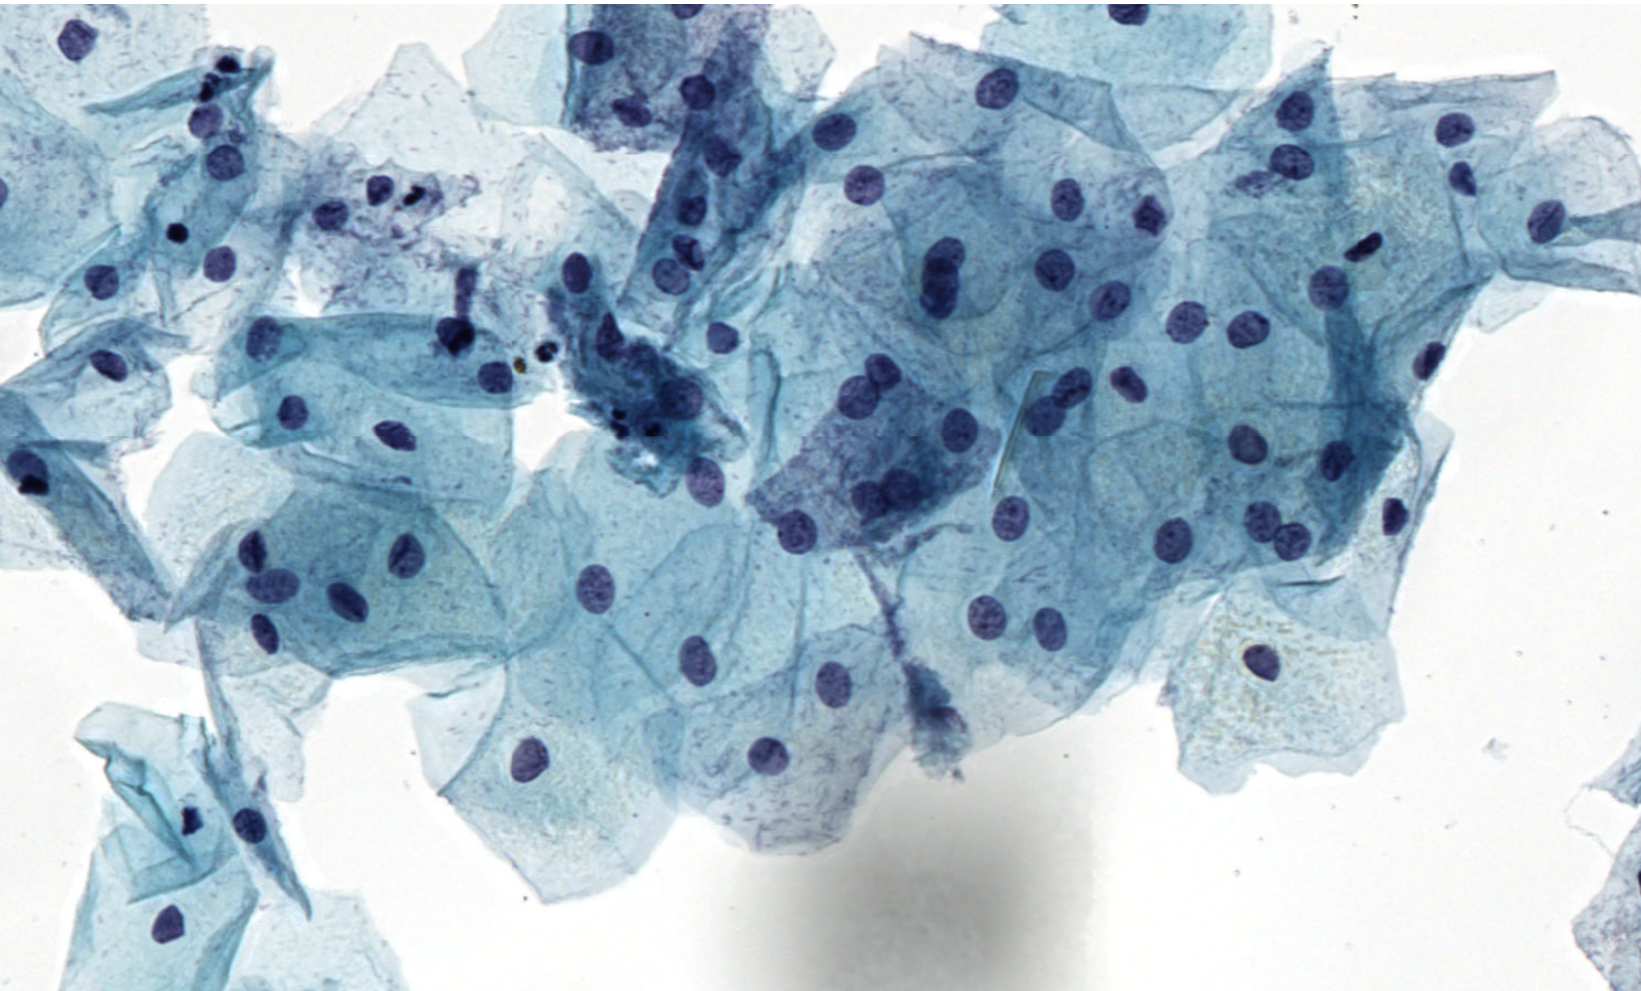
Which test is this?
Papanicolaou-stained cervical cytology.
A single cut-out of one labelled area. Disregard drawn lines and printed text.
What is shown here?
Interpretation: intermediate squamous cell(s).